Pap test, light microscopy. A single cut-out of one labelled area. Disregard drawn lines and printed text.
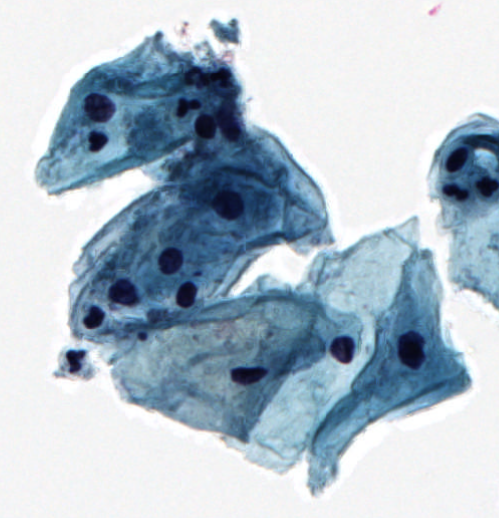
Read as intermediate squamous cell(s).